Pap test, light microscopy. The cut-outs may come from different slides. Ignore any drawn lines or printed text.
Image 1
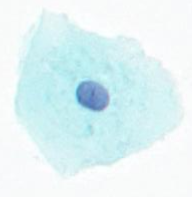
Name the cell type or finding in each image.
Read as intermediate squamous cell(s).
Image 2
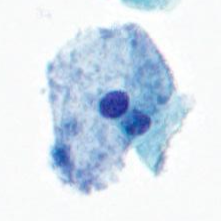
Gardnerella vaginalis.
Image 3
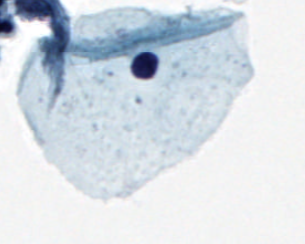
Interpretation: superficial squamous cell(s).
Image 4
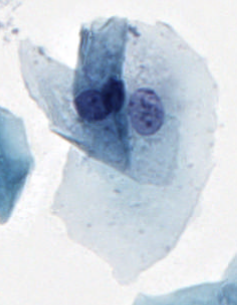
Seen here: intermediate squamous cell(s) (category: normal cellular component).
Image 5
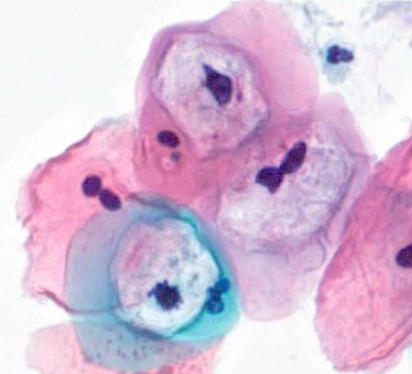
The finding here is LSIL.
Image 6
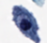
The finding here is LSIL.
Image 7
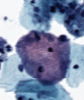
Read as Gardnerella vaginalis.
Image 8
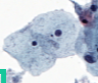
The finding here is superficial squamous cell(s).